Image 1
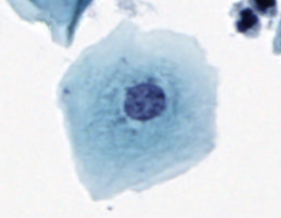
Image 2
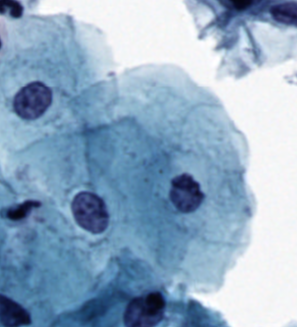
Gynecologic cytology (Pap test).
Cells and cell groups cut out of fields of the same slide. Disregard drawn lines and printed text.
{"image_1": "intermediate squamous cell(s)", "image_2": "intermediate squamous cell(s)"}